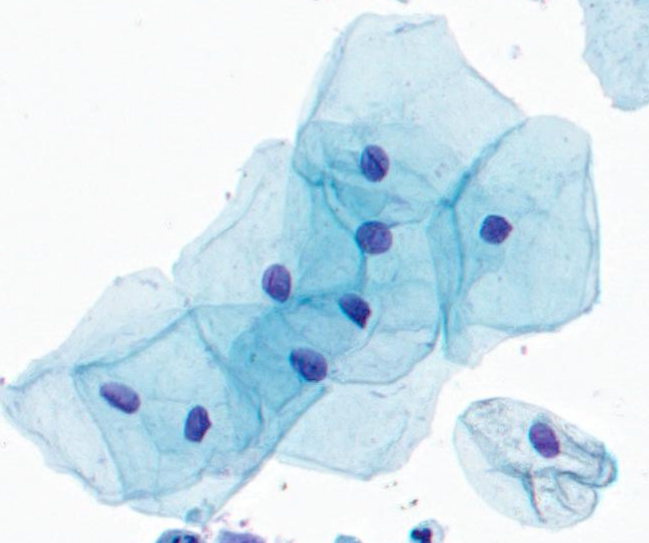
Cervical cytology, Papanicolaou stain.
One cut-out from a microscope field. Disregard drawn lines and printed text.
Finding: intermediate squamous cell(s)
Category: normal cellular component